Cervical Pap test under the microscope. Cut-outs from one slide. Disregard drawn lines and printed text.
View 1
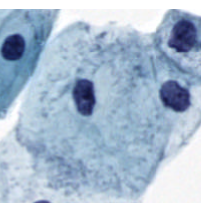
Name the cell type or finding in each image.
Intermediate squamous cell(s).
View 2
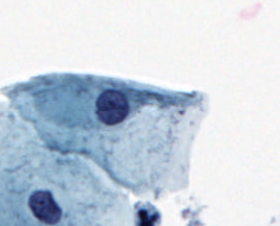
Seen here: intermediate squamous cell(s) (category: normal cellular component).
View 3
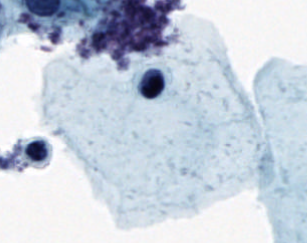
This shows superficial squamous cell(s).
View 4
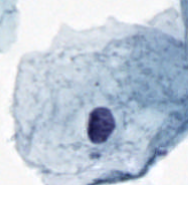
The finding here is intermediate squamous cell(s).